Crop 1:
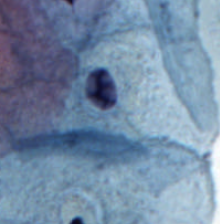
Papanicolaou-stained cervical cytology.
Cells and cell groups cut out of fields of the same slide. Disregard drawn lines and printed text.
Intermediate squamous cell(s).
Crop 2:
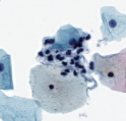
Interpretation: polymorphonuclear neutrophil(s).
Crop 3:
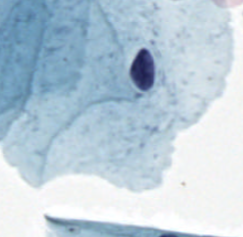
Interpretation: intermediate squamous cell(s).
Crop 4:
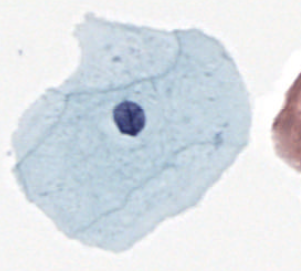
Intermediate squamous cell(s).